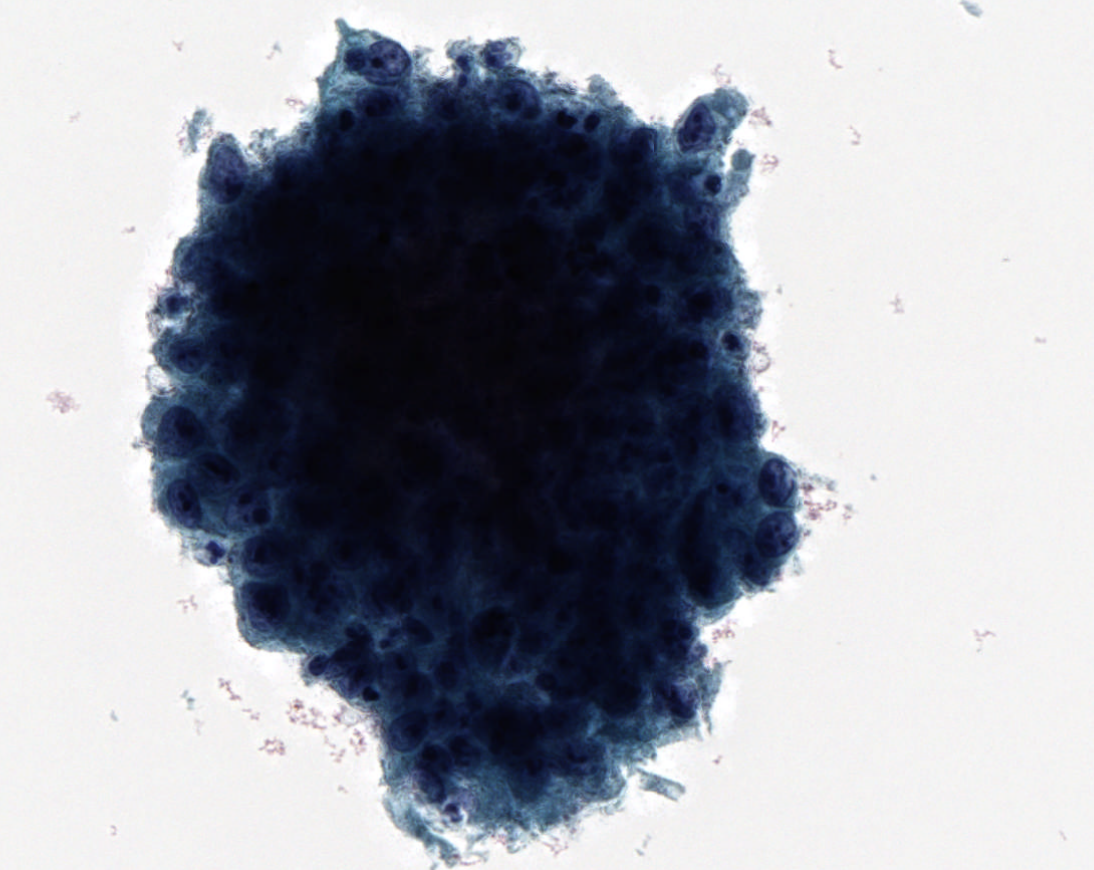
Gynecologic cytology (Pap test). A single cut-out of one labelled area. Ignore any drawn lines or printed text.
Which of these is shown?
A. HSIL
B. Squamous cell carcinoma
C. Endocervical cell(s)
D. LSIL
A. HSIL